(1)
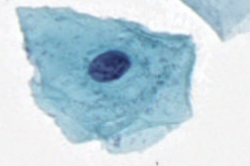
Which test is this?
Gynecologic cytology (Pap test).
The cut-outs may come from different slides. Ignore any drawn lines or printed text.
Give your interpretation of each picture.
Interpretation: intermediate squamous cell(s).
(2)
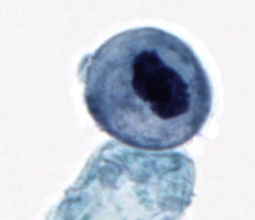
The finding here is high-grade squamous intraepithelial lesion (HSIL).
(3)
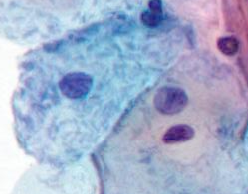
Gardnerella vaginalis.
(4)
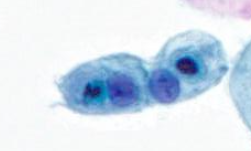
Interpretation: squamous metaplasia.
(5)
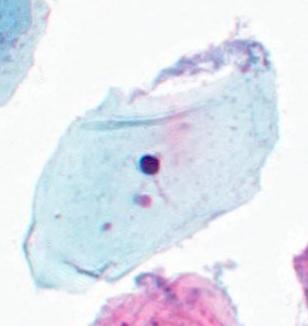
This shows superficial squamous cell(s).
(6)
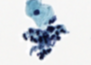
The finding here is polymorphonuclear neutrophil(s).
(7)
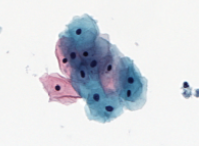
Read as superficial squamous cell(s).
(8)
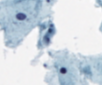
Read as Trichomonas vaginalis.